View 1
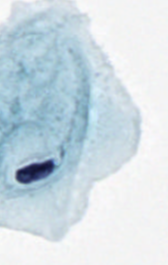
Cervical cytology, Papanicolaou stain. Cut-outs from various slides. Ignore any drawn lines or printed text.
{"finding": "superficial squamous cell(s)", "category": "normal cellular component"}
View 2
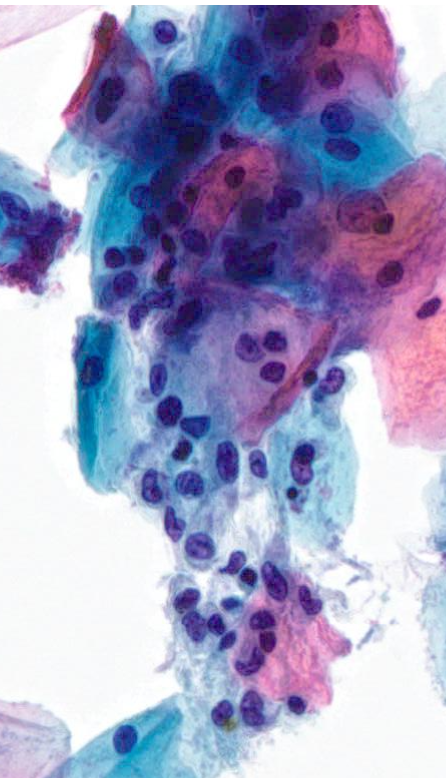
{"finding": "ASC-US", "category": "epithelial cell abnormality, squamous"}
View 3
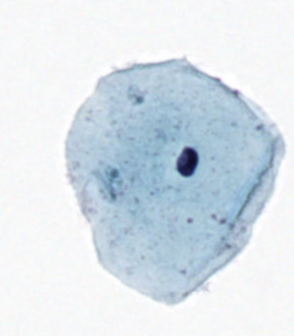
{"finding": "intermediate squamous cell(s)", "category": "normal cellular component"}
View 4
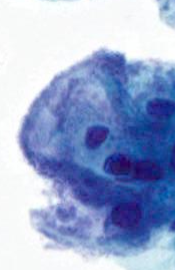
{"finding": "Gardnerella vaginalis", "category": "organism"}
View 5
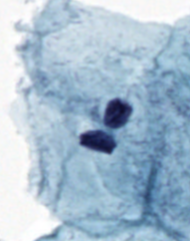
{"finding": "intermediate squamous cell(s)", "category": "normal cellular component"}
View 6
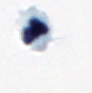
{"finding": "neutrophil(s)"}
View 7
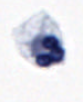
{"finding": "neutrophil(s)"}
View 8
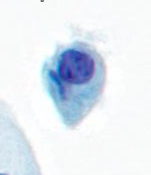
{"finding": "ASC-US", "category": "epithelial cell abnormality, squamous"}